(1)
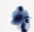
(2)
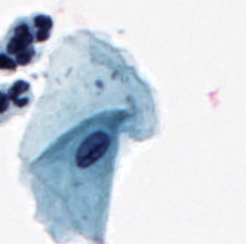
Cervical Pap test under the microscope.
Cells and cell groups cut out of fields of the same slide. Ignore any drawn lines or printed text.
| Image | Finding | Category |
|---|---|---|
| 1 | atypical squamous cells, cannot exclude HSIL (ASC-H) | epithelial cell abnormality, squamous |
| 2 | intermediate squamous cell(s) | normal cellular component |